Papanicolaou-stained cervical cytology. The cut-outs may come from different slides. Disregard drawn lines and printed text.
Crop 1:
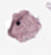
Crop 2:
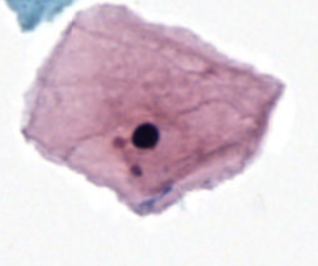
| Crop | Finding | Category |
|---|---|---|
| 1 | superficial squamous cell(s) | normal cellular component |
| 2 | superficial squamous cell(s) | normal cellular component |